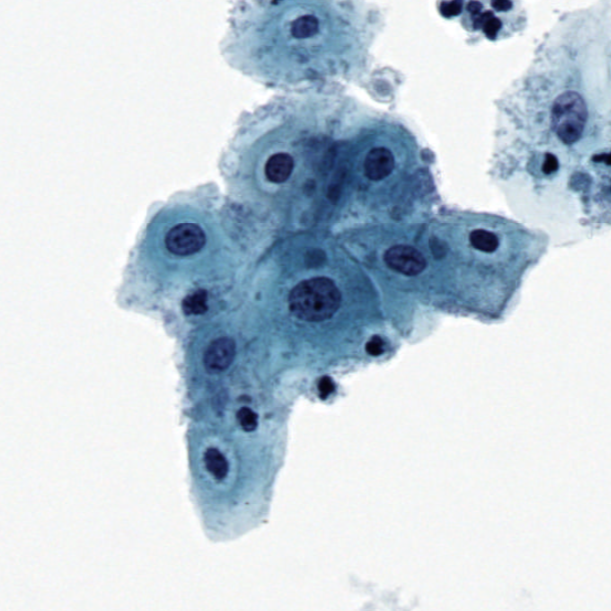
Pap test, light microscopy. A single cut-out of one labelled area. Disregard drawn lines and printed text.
{"finding": "intermediate squamous cell(s)", "category": "normal cellular component"}